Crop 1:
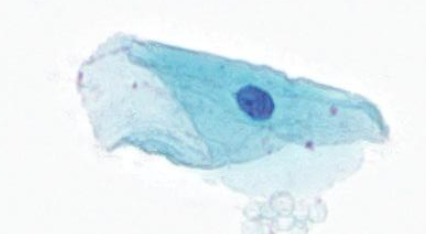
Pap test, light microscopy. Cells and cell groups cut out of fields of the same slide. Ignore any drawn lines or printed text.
Finding: intermediate squamous cell(s)
Category: normal cellular component
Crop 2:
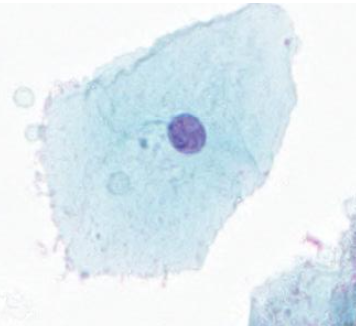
Finding: intermediate squamous cell(s)
Category: normal cellular component
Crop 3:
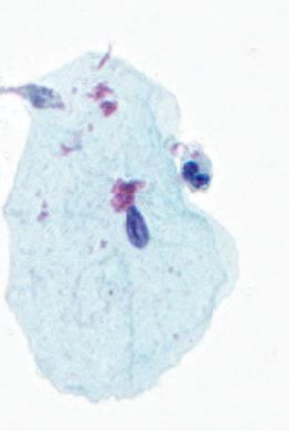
Finding: intermediate squamous cell(s)
Category: normal cellular component